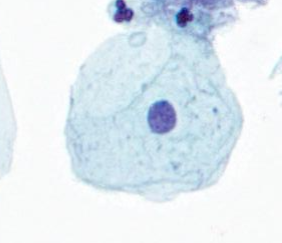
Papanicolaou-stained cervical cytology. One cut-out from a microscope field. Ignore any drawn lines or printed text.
The finding here is intermediate squamous cell(s).